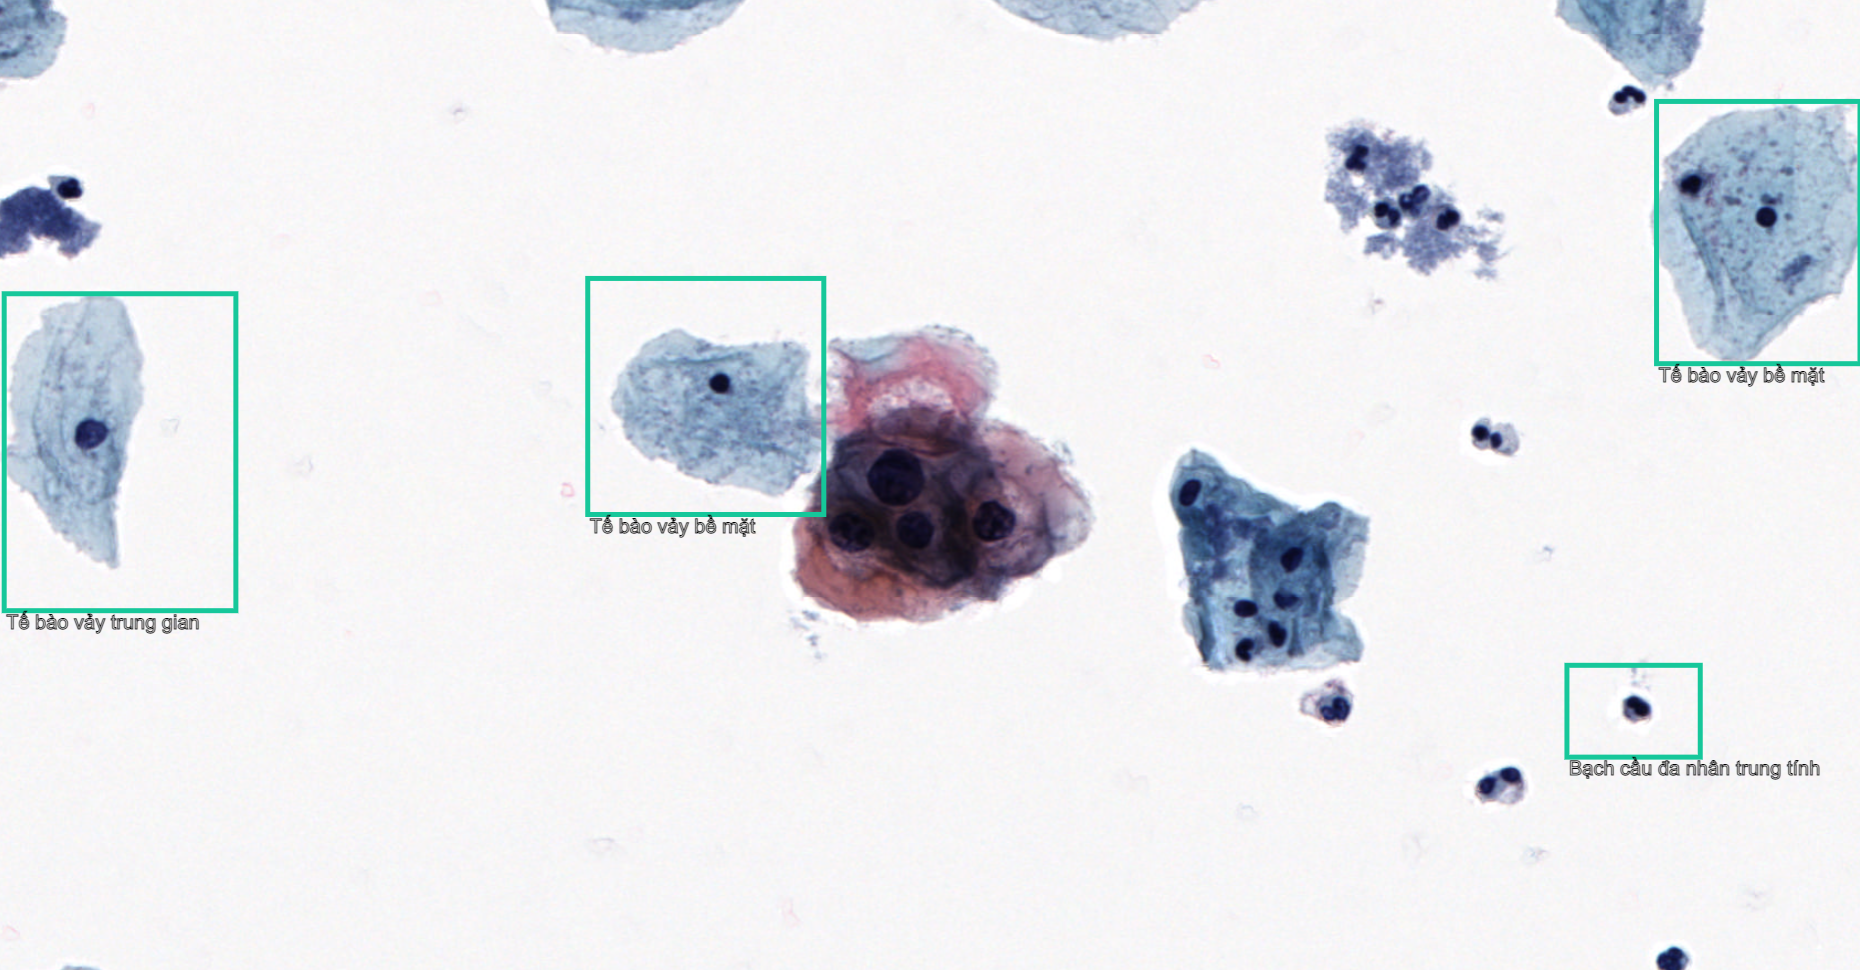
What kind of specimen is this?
Cervical Pap test under the microscope.
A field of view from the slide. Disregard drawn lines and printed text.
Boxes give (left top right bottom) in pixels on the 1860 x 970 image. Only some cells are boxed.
1. Intermediate squamous cell(s): (4 294 236 611)
2. Gardnerella vaginalis (shift in flora suggestive of bacterial vaginosis): (588 278 824 515)
3. Neutrophil(s): (1567 665 1700 757)
4. Superficial squamous cell(s): (1657 101 1860 364)